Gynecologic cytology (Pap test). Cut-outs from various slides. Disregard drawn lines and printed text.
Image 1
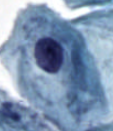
{"finding": "intermediate squamous cell(s)", "category": "normal cellular component"}
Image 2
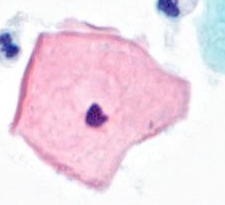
{"finding": "superficial squamous cell(s)", "category": "normal cellular component"}
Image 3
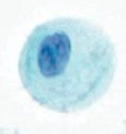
{"finding": "squamous metaplasia", "category": "non-neoplastic finding"}
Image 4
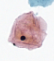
{"finding": "superficial squamous cell(s)", "category": "normal cellular component"}
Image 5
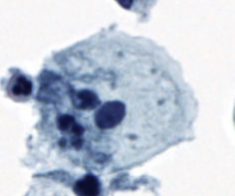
{"finding": "intermediate squamous cell(s)", "category": "normal cellular component"}